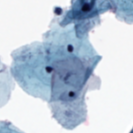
Pap test, light microscopy.
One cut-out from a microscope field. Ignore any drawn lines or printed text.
Superficial squamous cell(s). Category: normal cellular component.